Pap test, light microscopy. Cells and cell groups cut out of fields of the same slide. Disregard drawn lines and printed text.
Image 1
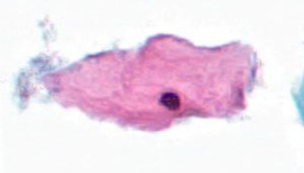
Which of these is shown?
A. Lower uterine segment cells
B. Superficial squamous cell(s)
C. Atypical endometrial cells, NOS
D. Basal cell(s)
B. Superficial squamous cell(s)
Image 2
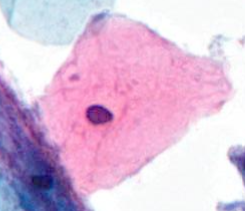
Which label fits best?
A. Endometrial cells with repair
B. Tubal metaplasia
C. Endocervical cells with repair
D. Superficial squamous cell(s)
D. Superficial squamous cell(s)
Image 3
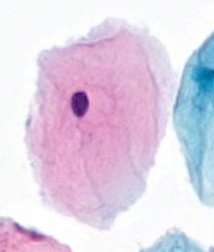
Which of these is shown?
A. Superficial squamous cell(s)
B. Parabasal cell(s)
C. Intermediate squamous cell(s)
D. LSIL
A. Superficial squamous cell(s)